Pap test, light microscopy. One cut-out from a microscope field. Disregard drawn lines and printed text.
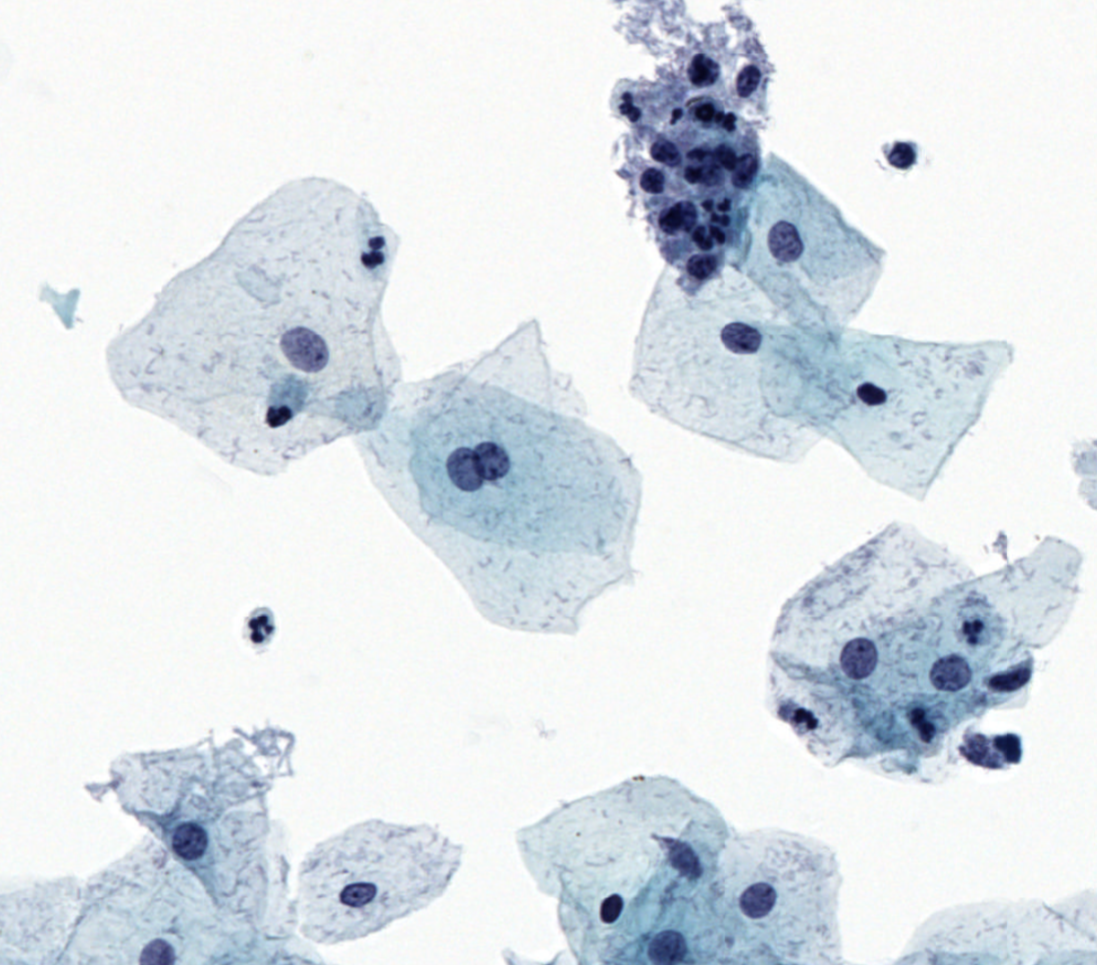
{"finding": "intermediate squamous cell(s)", "category": "normal cellular component"}